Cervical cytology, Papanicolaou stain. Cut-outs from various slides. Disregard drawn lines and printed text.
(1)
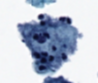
Finding: Gardnerella vaginalis (shift in flora suggestive of bacterial vaginosis)
Category: organism
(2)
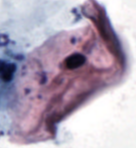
Finding: superficial squamous cell(s)
Category: normal cellular component